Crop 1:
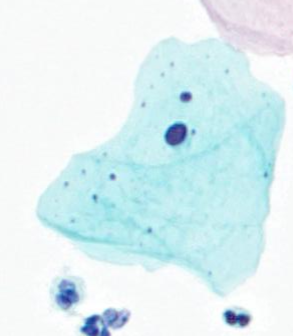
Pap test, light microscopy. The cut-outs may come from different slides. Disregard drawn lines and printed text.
Finding: superficial squamous cell(s)
Category: normal cellular component
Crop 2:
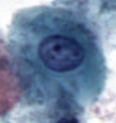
Finding: parabasal cell(s)
Category: normal cellular component
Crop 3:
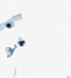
Finding: polymorphonuclear neutrophil(s)
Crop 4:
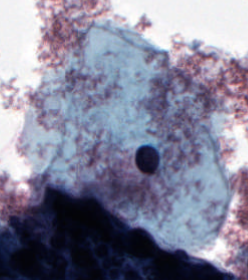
Finding: intermediate squamous cell(s)
Category: normal cellular component